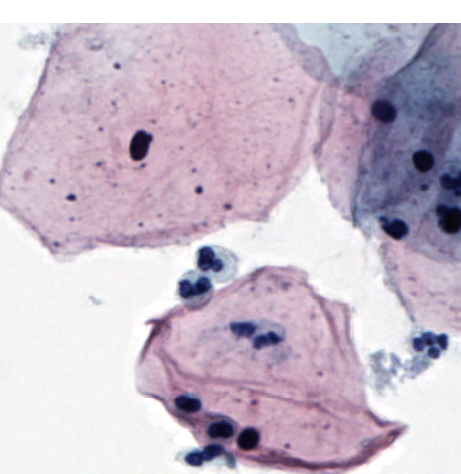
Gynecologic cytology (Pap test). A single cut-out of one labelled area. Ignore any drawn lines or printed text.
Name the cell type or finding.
Superficial squamous cell(s). Category: normal cellular component.